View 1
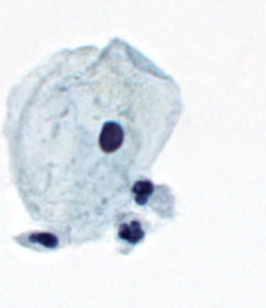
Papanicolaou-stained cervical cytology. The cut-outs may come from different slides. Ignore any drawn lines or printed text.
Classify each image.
Interpretation: intermediate squamous cell(s).
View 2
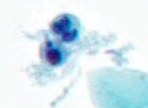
Interpretation: neutrophil(s).
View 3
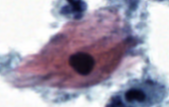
Superficial squamous cell(s).